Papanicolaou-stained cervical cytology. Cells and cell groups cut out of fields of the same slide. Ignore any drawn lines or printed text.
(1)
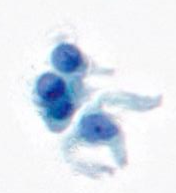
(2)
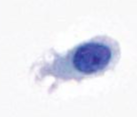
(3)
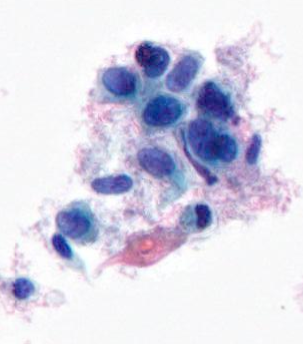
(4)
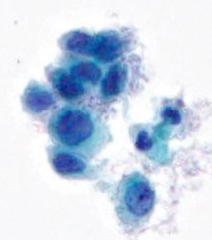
Image 1: high-grade squamous intraepithelial lesion (HSIL)
Image 2: high-grade squamous intraepithelial lesion (HSIL)
Image 3: high-grade squamous intraepithelial lesion (HSIL)
Image 4: high-grade squamous intraepithelial lesion (HSIL)